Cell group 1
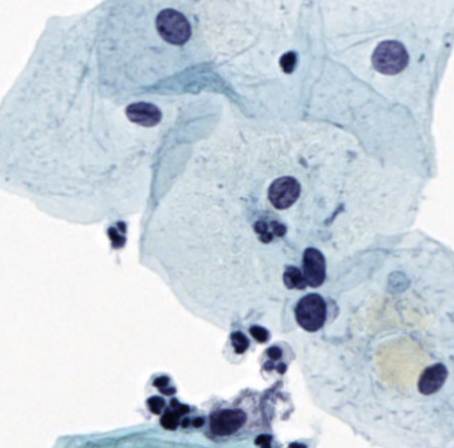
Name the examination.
Pap test, light microscopy.
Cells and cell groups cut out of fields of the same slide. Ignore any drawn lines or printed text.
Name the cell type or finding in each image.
Intermediate squamous cell(s).
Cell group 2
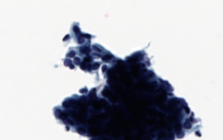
This shows atypical glandular cells, favor neoplastic.
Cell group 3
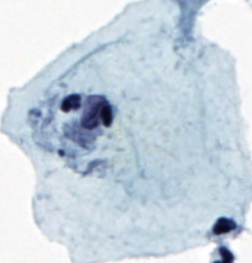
Seen here: intermediate squamous cell(s) (category: normal cellular component).
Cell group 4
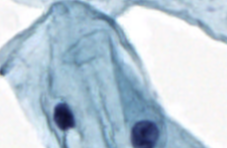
This shows intermediate squamous cell(s).